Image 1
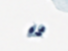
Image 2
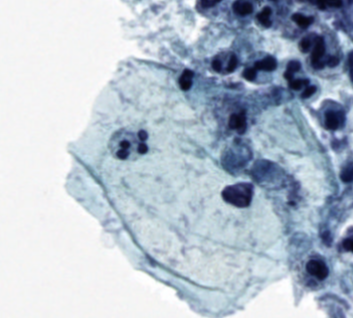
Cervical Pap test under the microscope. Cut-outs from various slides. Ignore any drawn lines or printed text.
Image 1: endocervical glandular cell(s)
Image 2: superficial squamous cell(s)